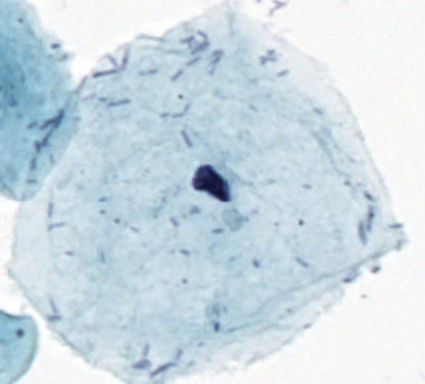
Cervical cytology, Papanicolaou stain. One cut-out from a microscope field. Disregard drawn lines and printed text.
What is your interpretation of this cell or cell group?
Seen here: superficial squamous cell(s) (category: normal cellular component).